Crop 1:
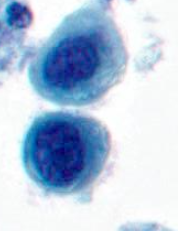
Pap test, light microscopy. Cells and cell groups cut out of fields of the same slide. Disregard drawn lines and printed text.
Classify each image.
This shows high-grade squamous intraepithelial lesion (HSIL).
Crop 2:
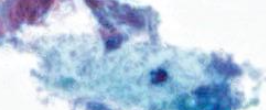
Seen here: shift in flora suggestive of bacterial vaginosis (category: organism).
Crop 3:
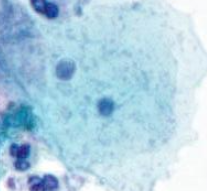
The finding here is shift in flora suggestive of bacterial vaginosis.